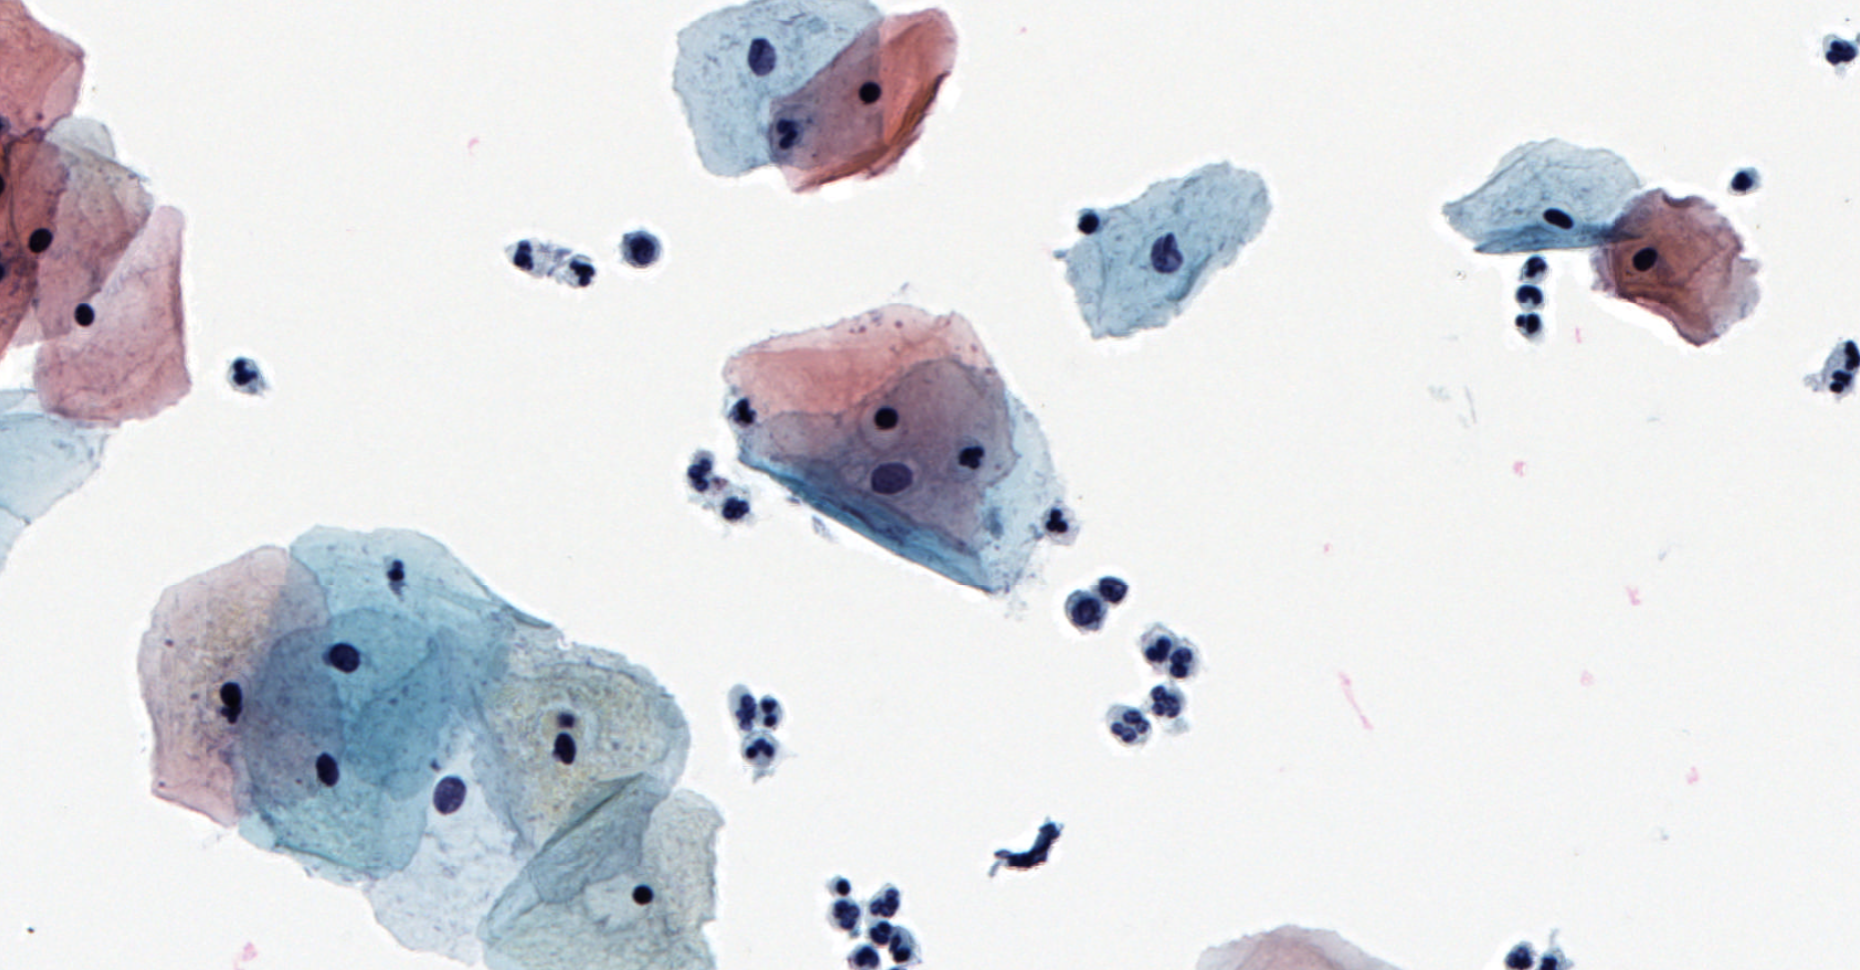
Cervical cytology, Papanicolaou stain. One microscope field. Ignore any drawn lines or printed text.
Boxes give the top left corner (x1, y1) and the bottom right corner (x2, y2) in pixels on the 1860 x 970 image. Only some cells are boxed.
Superficial squamous cell(s) at x1=4, y1=174, x2=247, y2=431
Intermediate squamous cell(s) at x1=148, y1=504, x2=496, y2=849
Superficial squamous cell(s) at x1=465, y1=737, x2=793, y2=970
Intermediate squamous cell(s) at x1=592, y1=0, x2=940, y2=230
Intermediate squamous cell(s) at x1=684, y1=331, x2=1123, y2=661
Intermediate squamous cell(s) at x1=1036, y1=121, x2=1346, y2=399
Superficial squamous cell(s) at x1=1580, y1=160, x2=1834, y2=388